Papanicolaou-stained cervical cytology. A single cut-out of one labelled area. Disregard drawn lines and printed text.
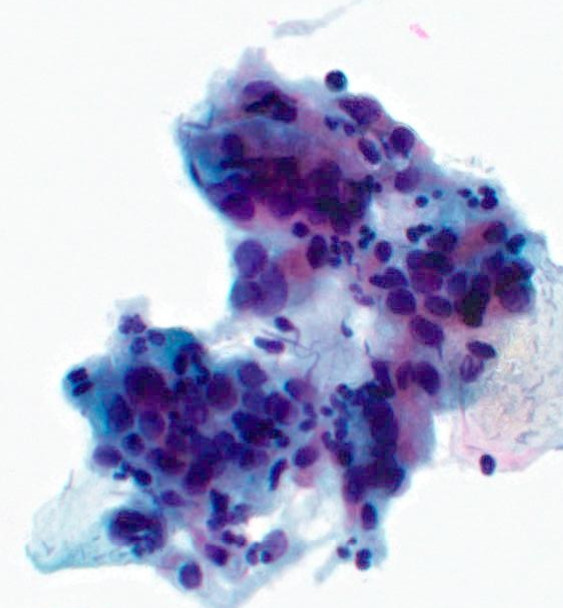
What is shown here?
The finding here is adenocarcinoma in situ.